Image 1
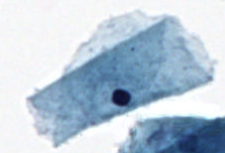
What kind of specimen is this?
Gynecologic cytology (Pap test).
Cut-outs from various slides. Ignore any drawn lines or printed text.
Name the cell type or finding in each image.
Superficial squamous cell(s). Category: normal cellular component.
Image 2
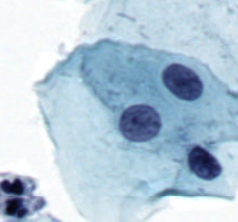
Intermediate squamous cell(s).
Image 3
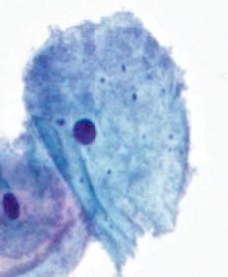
Seen here: Gardnerella vaginalis (shift in flora suggestive of bacterial vaginosis) (category: organism).
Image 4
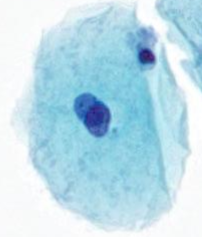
Interpretation: intermediate squamous cell(s).
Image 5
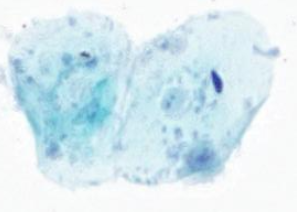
Superficial squamous cell(s).